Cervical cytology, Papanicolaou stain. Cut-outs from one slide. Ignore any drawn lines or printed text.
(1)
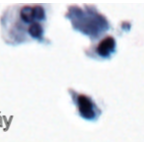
Finding: polymorphonuclear neutrophil(s)
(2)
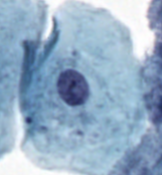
Finding: intermediate squamous cell(s)
Category: normal cellular component
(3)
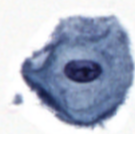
Finding: intermediate squamous cell(s)
Category: normal cellular component
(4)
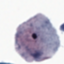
Finding: superficial squamous cell(s)
Category: normal cellular component